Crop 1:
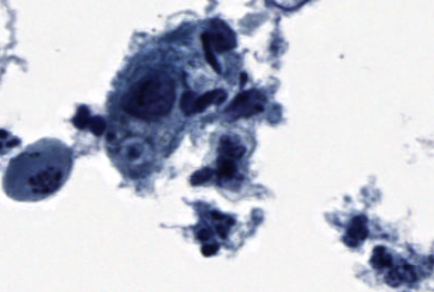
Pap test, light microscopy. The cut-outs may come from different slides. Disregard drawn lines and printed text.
Gardnerella vaginalis. Category: organism.
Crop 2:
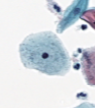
Interpretation: superficial squamous cell(s).
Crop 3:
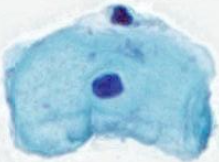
Read as superficial squamous cell(s).
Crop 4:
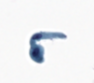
Squamous metaplasia. Category: non-neoplastic finding.
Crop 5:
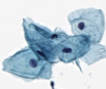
Intermediate squamous cell(s). Category: normal cellular component.